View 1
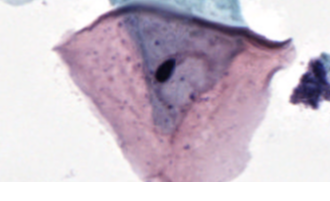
Gynecologic cytology (Pap test).
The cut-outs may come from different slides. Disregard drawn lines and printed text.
Finding: superficial squamous cell(s)
Category: normal cellular component
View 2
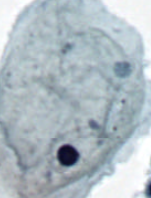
Finding: superficial squamous cell(s)
Category: normal cellular component
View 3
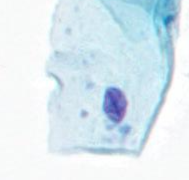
Finding: intermediate squamous cell(s)
Category: normal cellular component
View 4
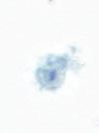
Finding: Trichomonas vaginalis
Category: organism
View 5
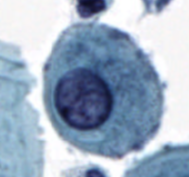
Finding: ASC-US
Category: epithelial cell abnormality, squamous